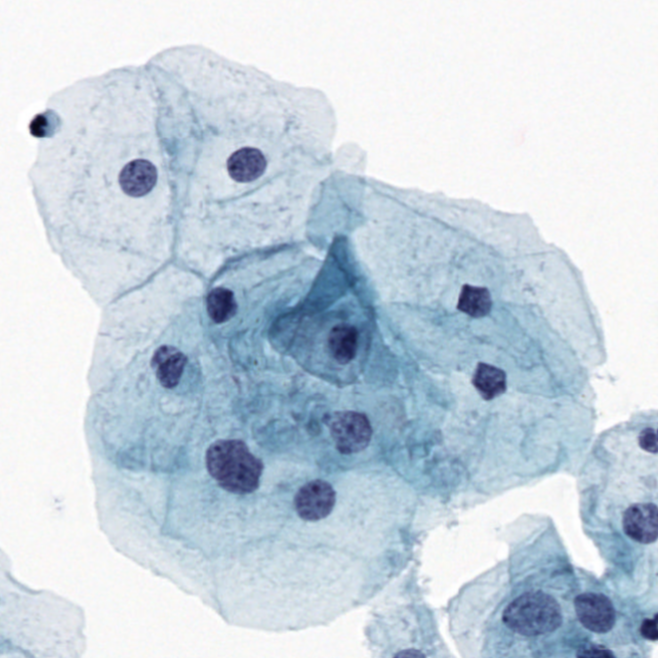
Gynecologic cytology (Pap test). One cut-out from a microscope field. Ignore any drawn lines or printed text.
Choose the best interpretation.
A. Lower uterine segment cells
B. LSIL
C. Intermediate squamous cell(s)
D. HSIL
C. Intermediate squamous cell(s)